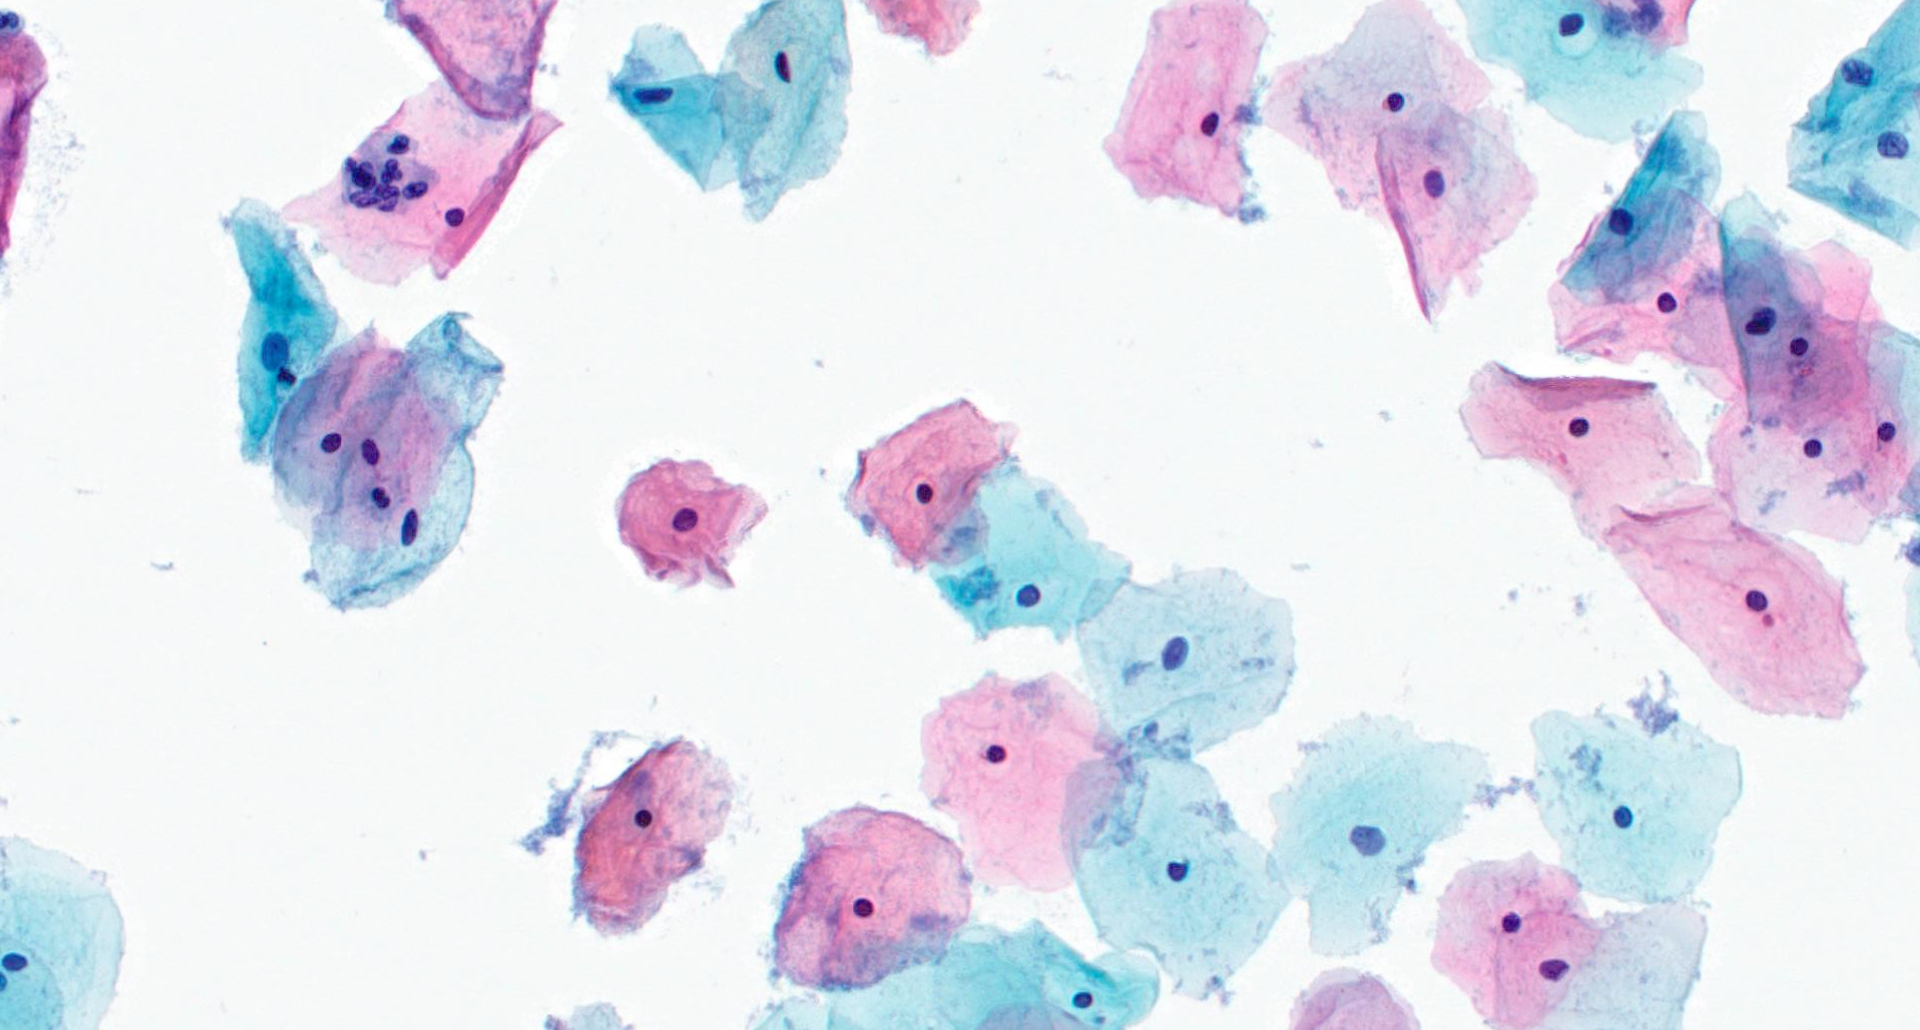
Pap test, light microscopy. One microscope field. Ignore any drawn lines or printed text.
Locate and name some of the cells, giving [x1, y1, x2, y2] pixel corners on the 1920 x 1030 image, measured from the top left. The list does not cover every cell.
Superficial squamous cell(s) at [250, 302, 582, 647]
Superficial squamous cell(s) at [503, 688, 778, 992]
Superficial squamous cell(s) at [586, 419, 776, 618]
Superficial squamous cell(s) at [744, 611, 1299, 1030]
Superficial squamous cell(s) at [1074, 0, 1539, 336]
Intermediate squamous cell(s) at [1238, 683, 1525, 961]
Superficial squamous cell(s) at [1421, 336, 1918, 762]